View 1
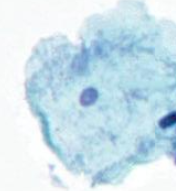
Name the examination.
Papanicolaou-stained cervical cytology.
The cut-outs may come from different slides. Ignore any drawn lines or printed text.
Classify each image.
The finding here is Gardnerella vaginalis (shift in flora suggestive of bacterial vaginosis).
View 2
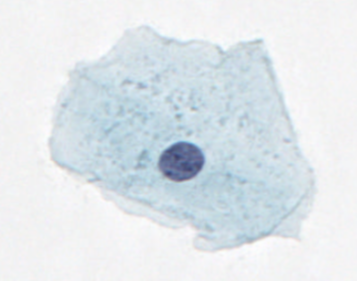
Interpretation: intermediate squamous cell(s).
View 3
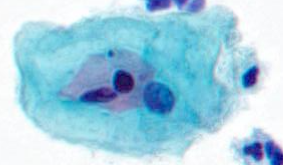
The finding here is intermediate squamous cell(s).
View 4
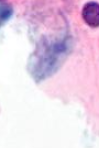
Trichomonas vaginalis.